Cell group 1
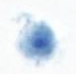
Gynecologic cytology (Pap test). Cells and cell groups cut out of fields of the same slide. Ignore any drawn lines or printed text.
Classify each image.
The finding here is Trichomonas vaginalis.
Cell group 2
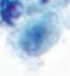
Interpretation: Trichomonas vaginalis.
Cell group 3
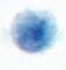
Interpretation: Trichomonas vaginalis.
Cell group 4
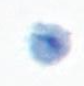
This shows Trichomonas vaginalis.
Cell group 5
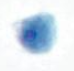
This shows Trichomonas vaginalis.